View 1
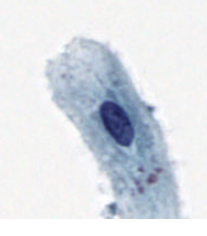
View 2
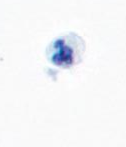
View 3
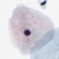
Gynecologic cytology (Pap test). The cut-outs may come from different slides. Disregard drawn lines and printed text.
View 1: intermediate squamous cell(s)
View 2: polymorphonuclear neutrophil(s)
View 3: superficial squamous cell(s)